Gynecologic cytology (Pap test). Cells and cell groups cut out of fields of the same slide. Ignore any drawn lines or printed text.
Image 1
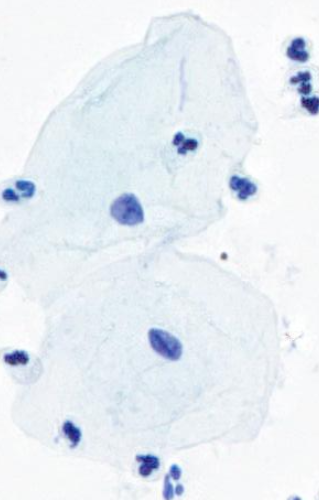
Finding: intermediate squamous cell(s)
Category: normal cellular component
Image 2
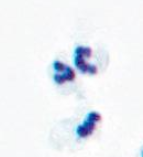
Finding: polymorphonuclear neutrophil(s)
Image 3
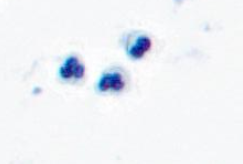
Finding: polymorphonuclear neutrophil(s)